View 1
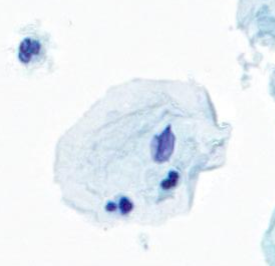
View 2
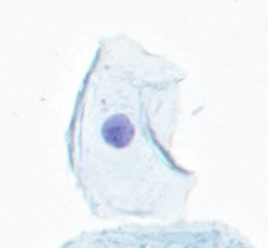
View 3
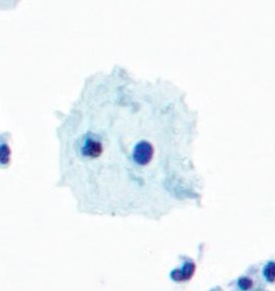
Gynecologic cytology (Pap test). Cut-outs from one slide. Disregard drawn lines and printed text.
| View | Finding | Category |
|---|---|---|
| 1 | intermediate squamous cell(s) | normal cellular component |
| 2 | intermediate squamous cell(s) | normal cellular component |
| 3 | superficial squamous cell(s) | normal cellular component |